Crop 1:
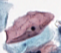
Pap test, light microscopy.
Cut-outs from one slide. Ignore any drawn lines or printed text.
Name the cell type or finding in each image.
This shows superficial squamous cell(s).
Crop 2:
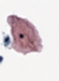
This shows superficial squamous cell(s).
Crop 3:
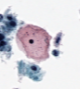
Superficial squamous cell(s).
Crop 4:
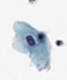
Read as intermediate squamous cell(s).
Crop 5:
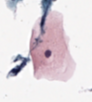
Interpretation: superficial squamous cell(s).
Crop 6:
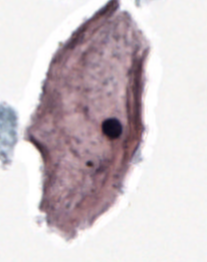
Superficial squamous cell(s). Category: normal cellular component.